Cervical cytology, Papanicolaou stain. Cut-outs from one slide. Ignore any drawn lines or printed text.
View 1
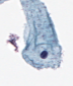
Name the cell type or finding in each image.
The finding here is intermediate squamous cell(s).
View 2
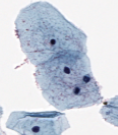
The finding here is intermediate squamous cell(s).
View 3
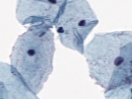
Interpretation: intermediate squamous cell(s).
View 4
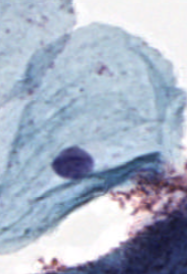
The finding here is intermediate squamous cell(s).
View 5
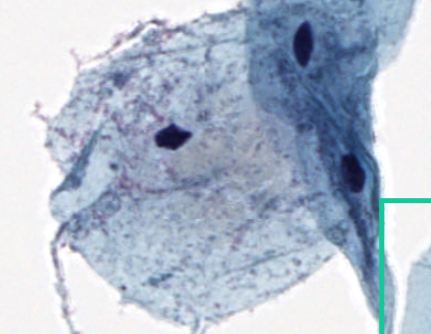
Shift in flora suggestive of bacterial vaginosis. Category: organism.